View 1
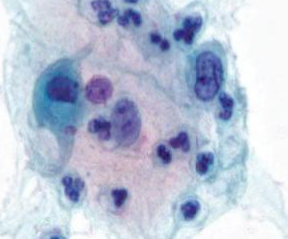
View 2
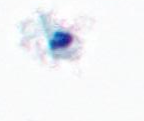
Cervical Pap test under the microscope.
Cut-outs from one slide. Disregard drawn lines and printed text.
View 1: HSIL
View 2: polymorphonuclear neutrophil(s)